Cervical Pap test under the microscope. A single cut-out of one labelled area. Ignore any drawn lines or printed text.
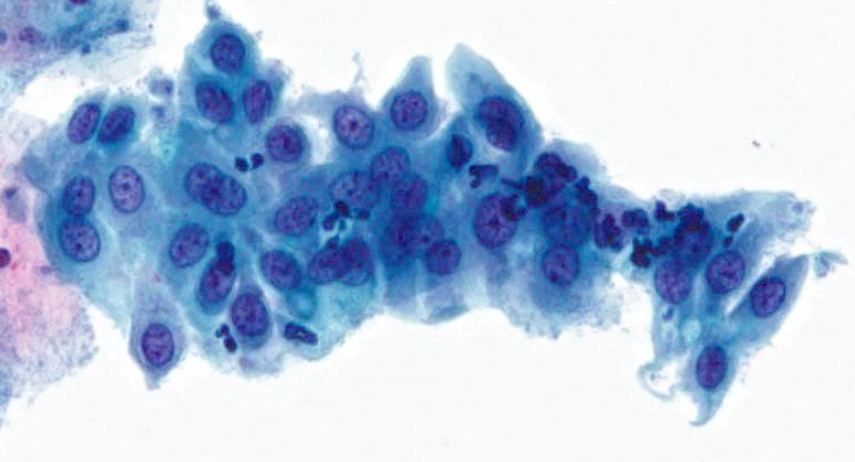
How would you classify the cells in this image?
Interpretation: squamous metaplasia.